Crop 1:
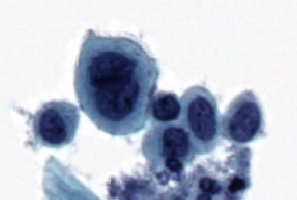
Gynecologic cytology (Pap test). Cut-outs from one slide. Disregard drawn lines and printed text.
Interpretation: HSIL.
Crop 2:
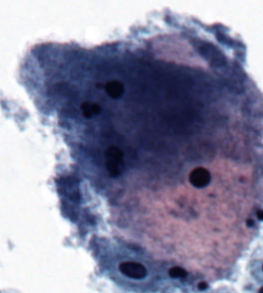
Gardnerella vaginalis.
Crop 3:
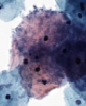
Gardnerella vaginalis.
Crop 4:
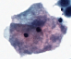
Read as Gardnerella vaginalis.
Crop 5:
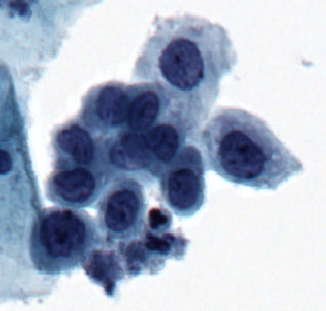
Seen here: HSIL (category: epithelial cell abnormality, squamous).